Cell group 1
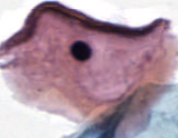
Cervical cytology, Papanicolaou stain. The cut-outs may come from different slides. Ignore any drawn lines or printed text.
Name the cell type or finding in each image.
Read as superficial squamous cell(s).
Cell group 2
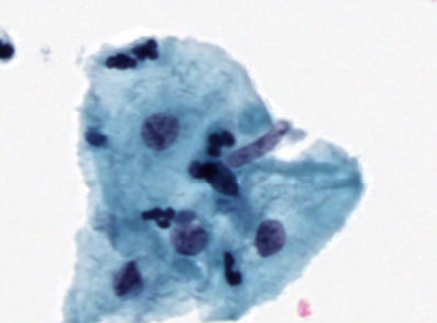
Read as intermediate squamous cell(s).
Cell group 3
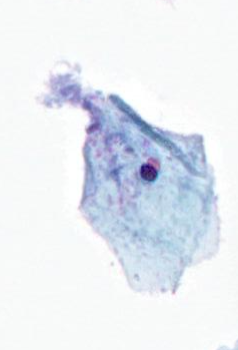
This shows Gardnerella vaginalis (shift in flora suggestive of bacterial vaginosis).
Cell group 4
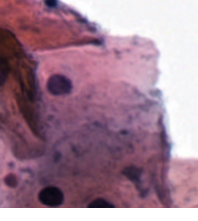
This shows superficial squamous cell(s).
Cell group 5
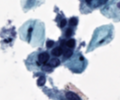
HSIL. Category: epithelial cell abnormality, squamous.
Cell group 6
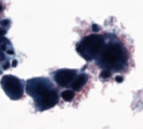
The finding here is cell(s) infected with herpes simplex virus (HSV).